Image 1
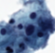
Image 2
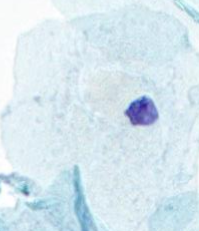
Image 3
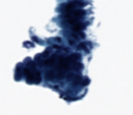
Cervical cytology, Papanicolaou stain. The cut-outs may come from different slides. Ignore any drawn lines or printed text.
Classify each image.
Image 1: ASC-US
Image 2: intermediate squamous cell(s)
Image 3: endocervical glandular cell(s)